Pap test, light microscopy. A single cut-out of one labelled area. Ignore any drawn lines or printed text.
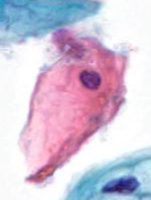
Superficial squamous cell(s).